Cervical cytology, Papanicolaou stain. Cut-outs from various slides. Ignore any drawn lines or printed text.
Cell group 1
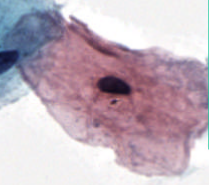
{"finding": "superficial squamous cell(s)", "category": "normal cellular component"}
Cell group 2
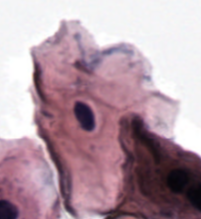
{"finding": "superficial squamous cell(s)", "category": "normal cellular component"}
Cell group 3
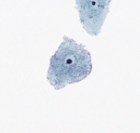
{"finding": "squamous cell(s) with a perinuclear halo"}
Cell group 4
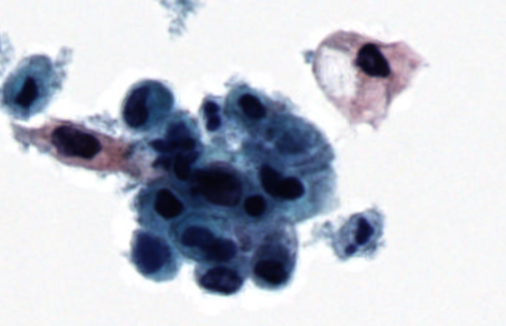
{"finding": "HSIL", "category": "epithelial cell abnormality, squamous"}
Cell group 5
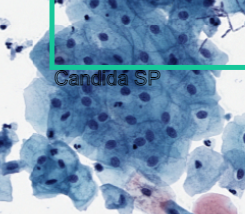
{"finding": "Candida spp.", "category": "organism"}